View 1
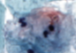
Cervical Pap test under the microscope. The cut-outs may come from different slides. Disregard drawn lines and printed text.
Finding: Gardnerella vaginalis
Category: organism
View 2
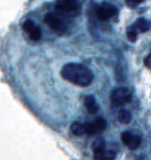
Finding: intermediate squamous cell(s)
Category: normal cellular component
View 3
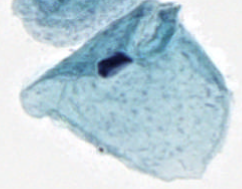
Finding: intermediate squamous cell(s)
Category: normal cellular component
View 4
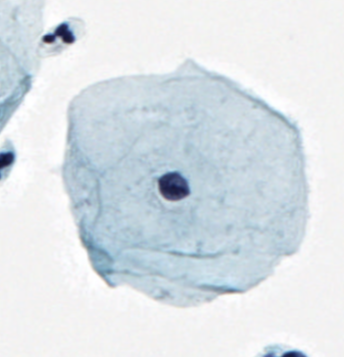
Finding: intermediate squamous cell(s)
Category: normal cellular component
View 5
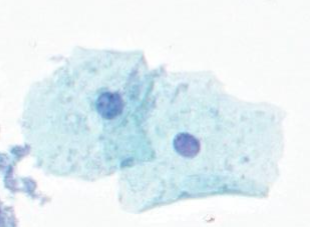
Finding: intermediate squamous cell(s)
Category: normal cellular component
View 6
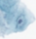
Finding: squamous cell(s) with a perinuclear halo
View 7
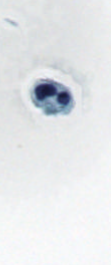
Finding: neutrophil(s)
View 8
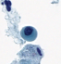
Finding: parabasal cell(s)
Category: normal cellular component